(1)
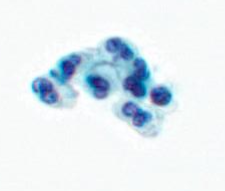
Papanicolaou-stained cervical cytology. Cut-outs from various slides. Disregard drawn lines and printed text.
Finding: neutrophil(s)
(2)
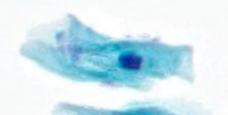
Finding: intermediate squamous cell(s)
Category: normal cellular component
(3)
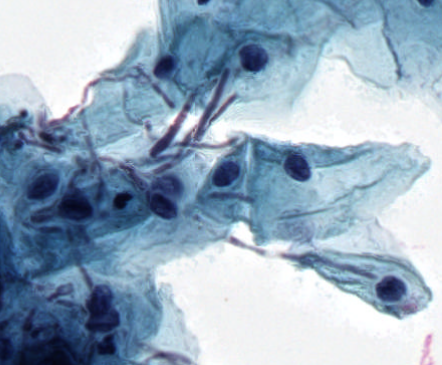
Finding: Candida spp.
Category: organism
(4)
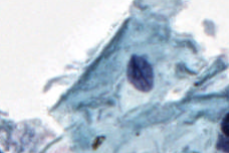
Finding: intermediate squamous cell(s)
Category: normal cellular component